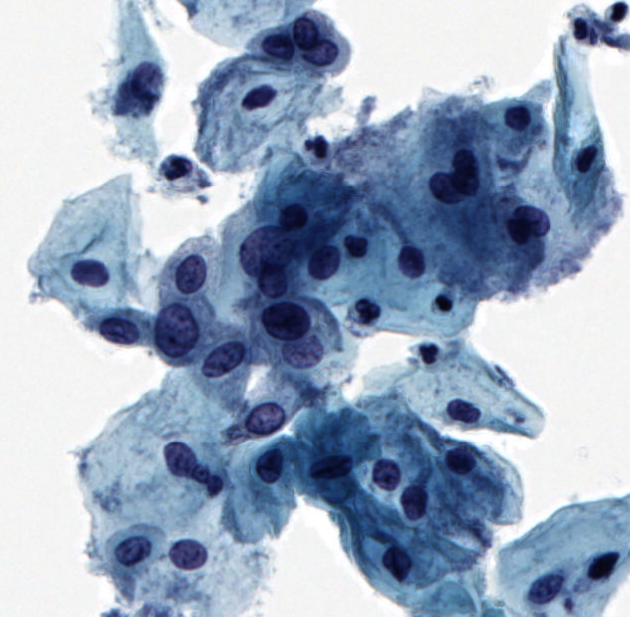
Cervical Pap test under the microscope.
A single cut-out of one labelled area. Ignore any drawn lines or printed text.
Seen here: LSIL (category: epithelial cell abnormality, squamous).